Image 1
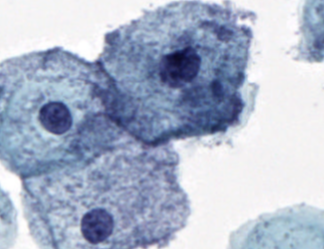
Pap test, light microscopy.
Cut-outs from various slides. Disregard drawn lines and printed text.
Seen here: shift in flora suggestive of bacterial vaginosis (category: organism).
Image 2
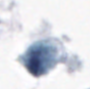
Interpretation: Trichomonas vaginalis.